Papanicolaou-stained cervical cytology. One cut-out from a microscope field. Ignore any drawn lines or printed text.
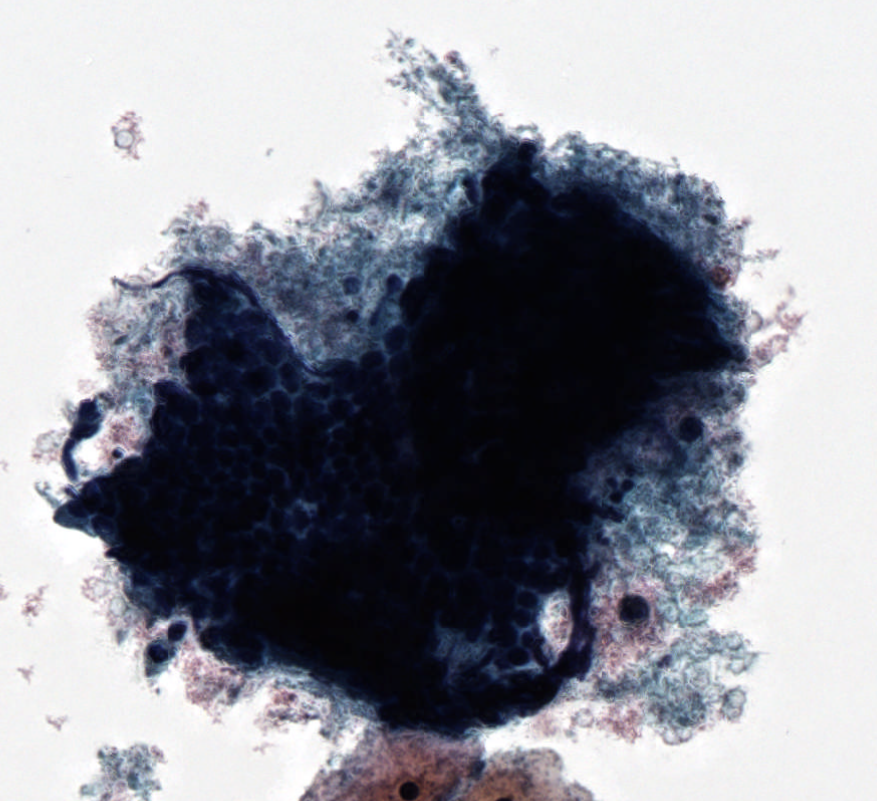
{"finding": "atypical glandular cells, NOS", "category": "epithelial cell abnormality, glandular"}